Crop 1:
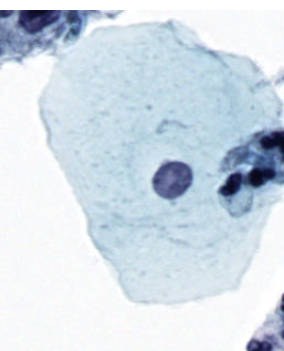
Papanicolaou-stained cervical cytology.
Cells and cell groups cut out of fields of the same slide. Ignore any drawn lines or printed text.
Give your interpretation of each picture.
Seen here: intermediate squamous cell(s) (category: normal cellular component).
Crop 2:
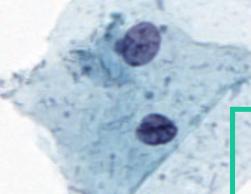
This shows intermediate squamous cell(s).
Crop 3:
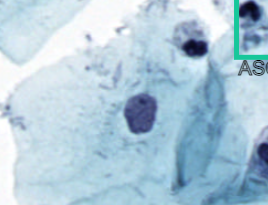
This shows intermediate squamous cell(s).